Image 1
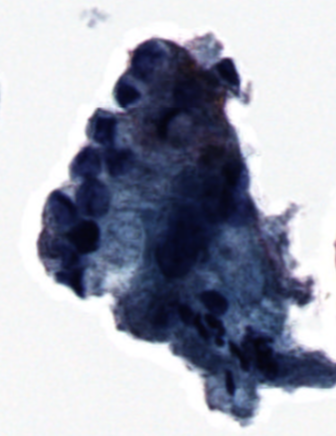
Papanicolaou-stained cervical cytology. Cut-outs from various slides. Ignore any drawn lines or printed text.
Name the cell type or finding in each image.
The finding here is endocervical cell(s).
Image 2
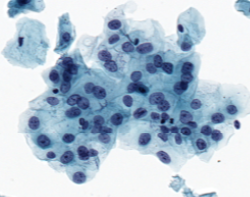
Seen here: LSIL (category: epithelial cell abnormality, squamous).
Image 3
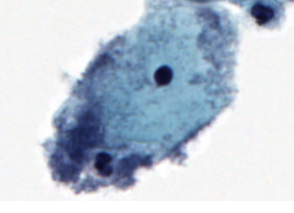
The finding here is superficial squamous cell(s).
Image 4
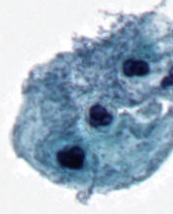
Intermediate squamous cell(s). Category: normal cellular component.
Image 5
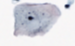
Interpretation: superficial squamous cell(s).